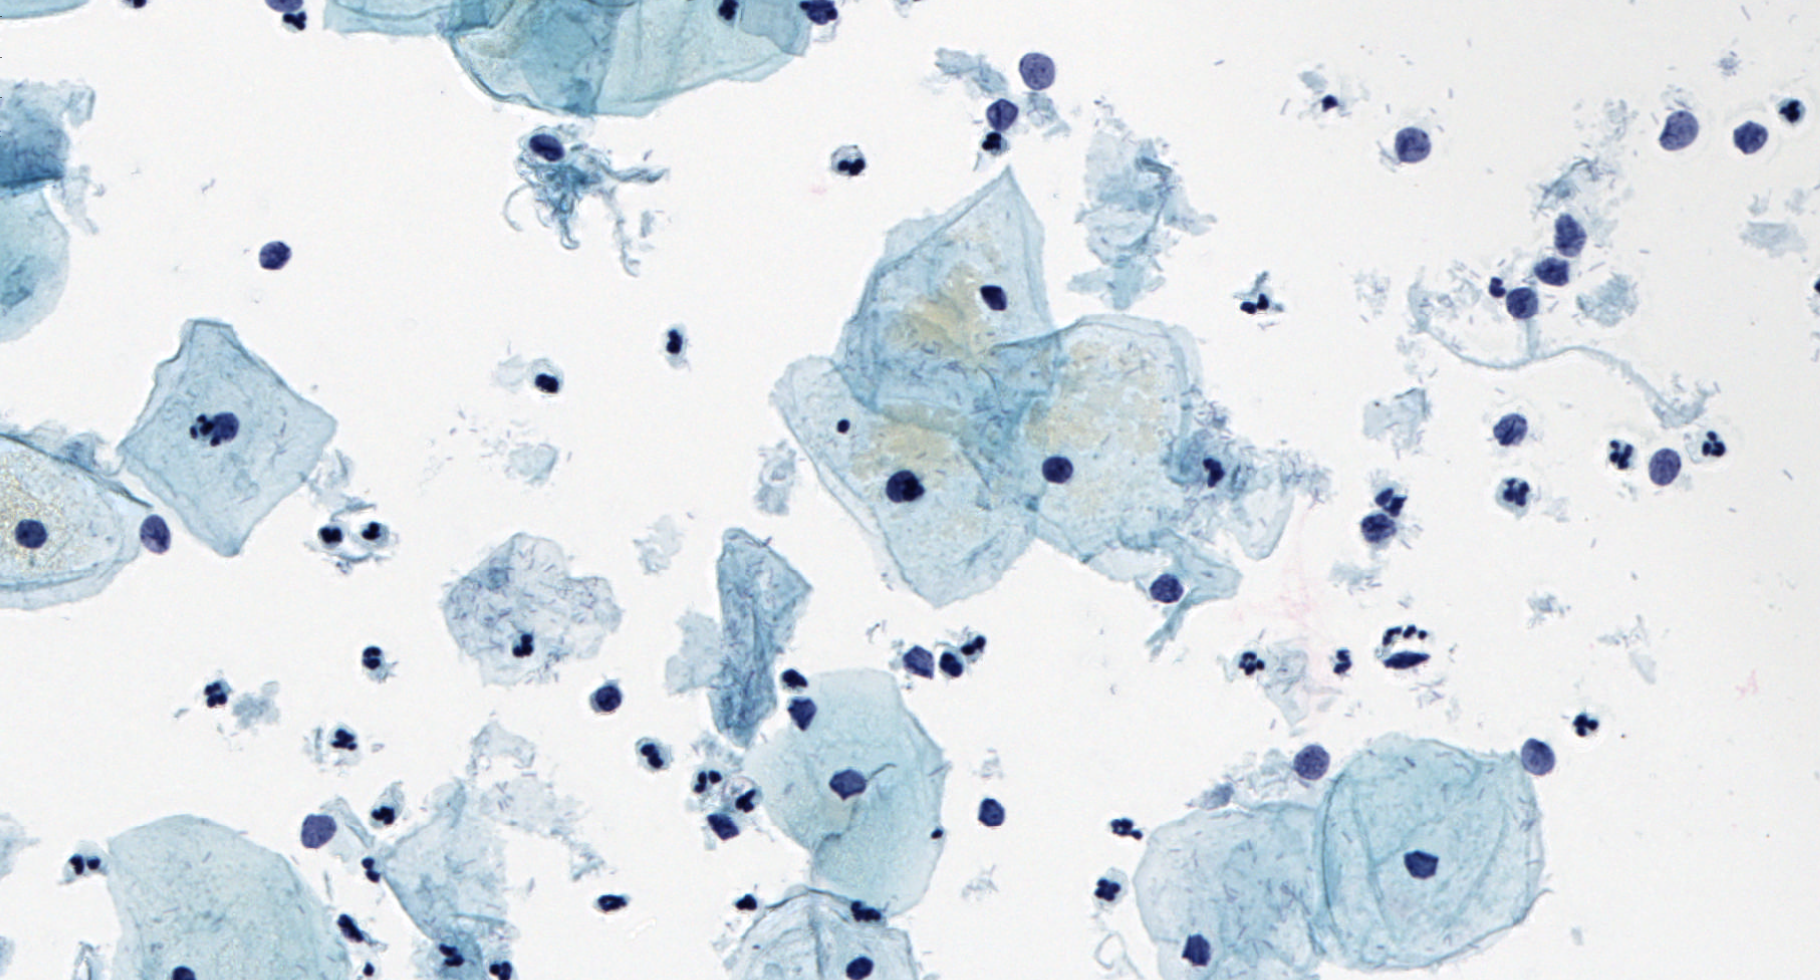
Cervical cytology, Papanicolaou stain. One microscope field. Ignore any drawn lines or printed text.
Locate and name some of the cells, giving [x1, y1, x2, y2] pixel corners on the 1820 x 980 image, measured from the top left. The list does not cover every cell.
Intermediate squamous cell(s) at [73, 301, 383, 574]
Intermediate squamous cell(s) at [109, 314, 348, 558]
Lymphocyte(s) at [231, 212, 314, 294]
Lymphocyte(s) at [274, 787, 347, 861]
Intermediate squamous cell(s) at [424, 494, 634, 713]
Lymphocyte(s) at [963, 779, 1021, 843]
Lymphocyte(s) at [1264, 709, 1364, 804]
Intermediate squamous cell(s) at [1287, 696, 1610, 980]
Intermediate squamous cell(s) at [1298, 723, 1558, 973]
Lymphocyte(s) at [1371, 74, 1472, 192]
Lymphocyte(s) at [1383, 114, 1453, 197]
Lymphocyte(s) at [1627, 84, 1709, 176]
Lymphocyte(s) at [1638, 438, 1686, 493]
Lymphocyte(s) at [1646, 436, 1682, 527]
Lymphocyte(s) at [1721, 95, 1776, 183]